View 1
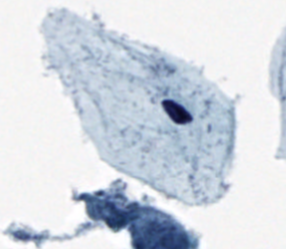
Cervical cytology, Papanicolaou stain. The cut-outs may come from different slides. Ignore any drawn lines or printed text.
This shows superficial squamous cell(s).
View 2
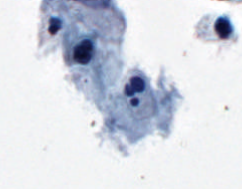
Intermediate squamous cell(s).
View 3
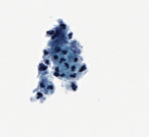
Read as neutrophil(s).
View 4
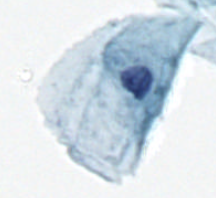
Seen here: intermediate squamous cell(s) (category: normal cellular component).
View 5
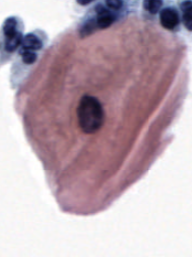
Read as superficial squamous cell(s).
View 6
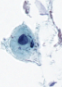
Parabasal cell(s). Category: normal cellular component.